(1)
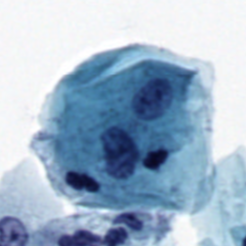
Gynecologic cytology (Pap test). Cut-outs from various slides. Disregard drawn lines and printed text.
Interpretation: intermediate squamous cell(s).
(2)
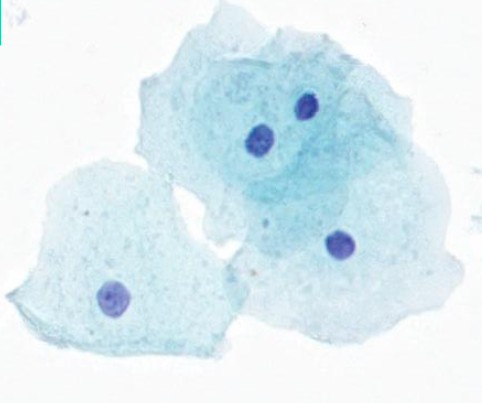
This shows intermediate squamous cell(s).
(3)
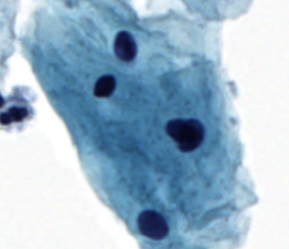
Seen here: superficial squamous cell(s) (category: normal cellular component).
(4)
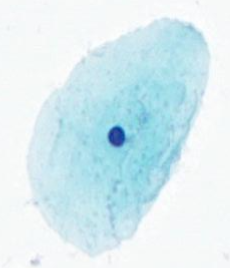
This shows superficial squamous cell(s).
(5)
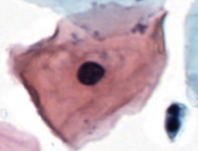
ASC-US.
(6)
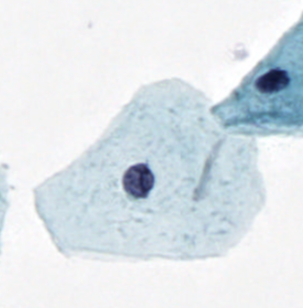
The finding here is intermediate squamous cell(s).